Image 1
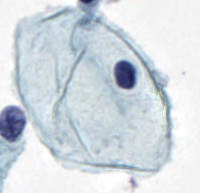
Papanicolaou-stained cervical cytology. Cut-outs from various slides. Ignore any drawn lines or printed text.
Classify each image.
Intermediate squamous cell(s). Category: normal cellular component.
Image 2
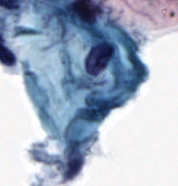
This shows intermediate squamous cell(s).
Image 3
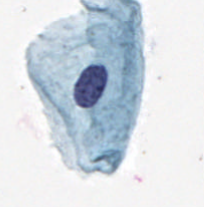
Interpretation: intermediate squamous cell(s).
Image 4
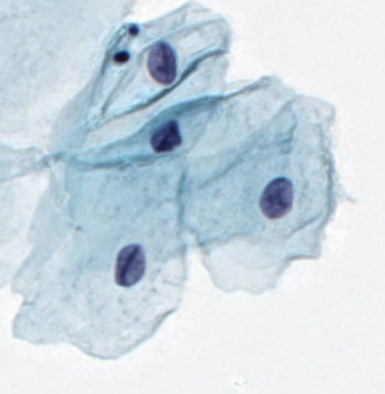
Interpretation: intermediate squamous cell(s).
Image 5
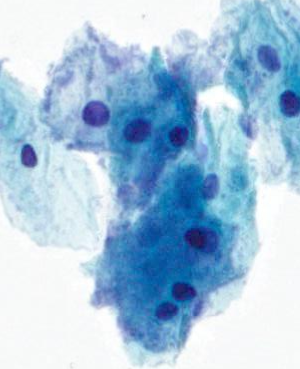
This shows shift in flora suggestive of bacterial vaginosis.
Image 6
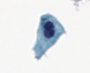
The finding here is low-grade squamous intraepithelial lesion (LSIL).
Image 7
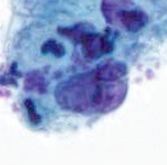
Seen here: ASC-US (category: epithelial cell abnormality, squamous).
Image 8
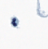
Polymorphonuclear neutrophil(s).